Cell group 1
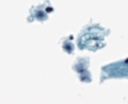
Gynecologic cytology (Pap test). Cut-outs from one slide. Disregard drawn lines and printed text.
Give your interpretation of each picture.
Trichomonas vaginalis.
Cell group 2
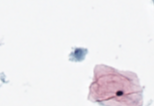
Read as Trichomonas vaginalis.
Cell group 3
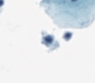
Interpretation: Trichomonas vaginalis.
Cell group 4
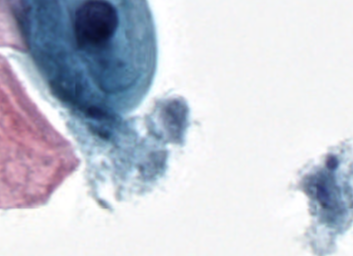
Read as Trichomonas vaginalis.